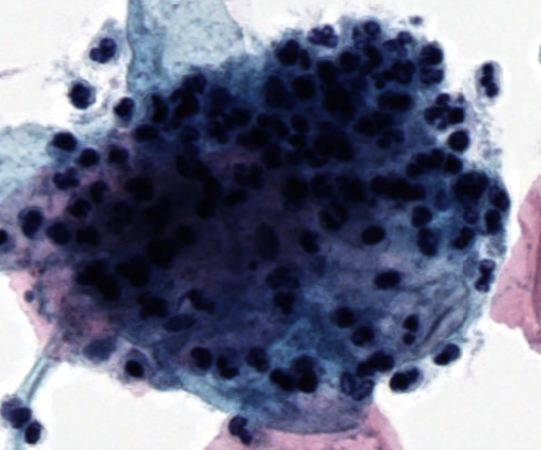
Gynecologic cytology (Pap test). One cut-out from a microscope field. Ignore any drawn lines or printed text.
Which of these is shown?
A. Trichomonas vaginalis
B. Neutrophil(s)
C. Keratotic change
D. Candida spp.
B. Neutrophil(s)